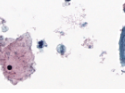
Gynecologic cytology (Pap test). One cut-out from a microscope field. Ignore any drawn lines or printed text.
Interpretation: Trichomonas vaginalis.